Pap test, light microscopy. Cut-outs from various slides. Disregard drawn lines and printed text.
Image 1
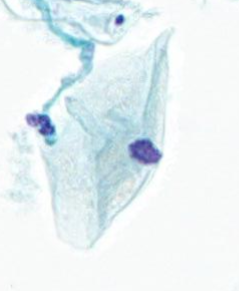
The finding here is intermediate squamous cell(s).
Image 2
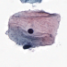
The finding here is superficial squamous cell(s).
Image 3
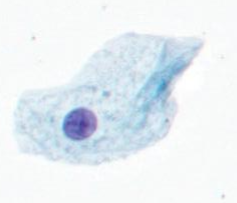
Seen here: intermediate squamous cell(s) (category: normal cellular component).
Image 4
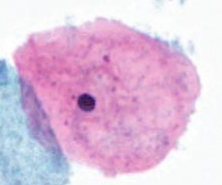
This shows superficial squamous cell(s).